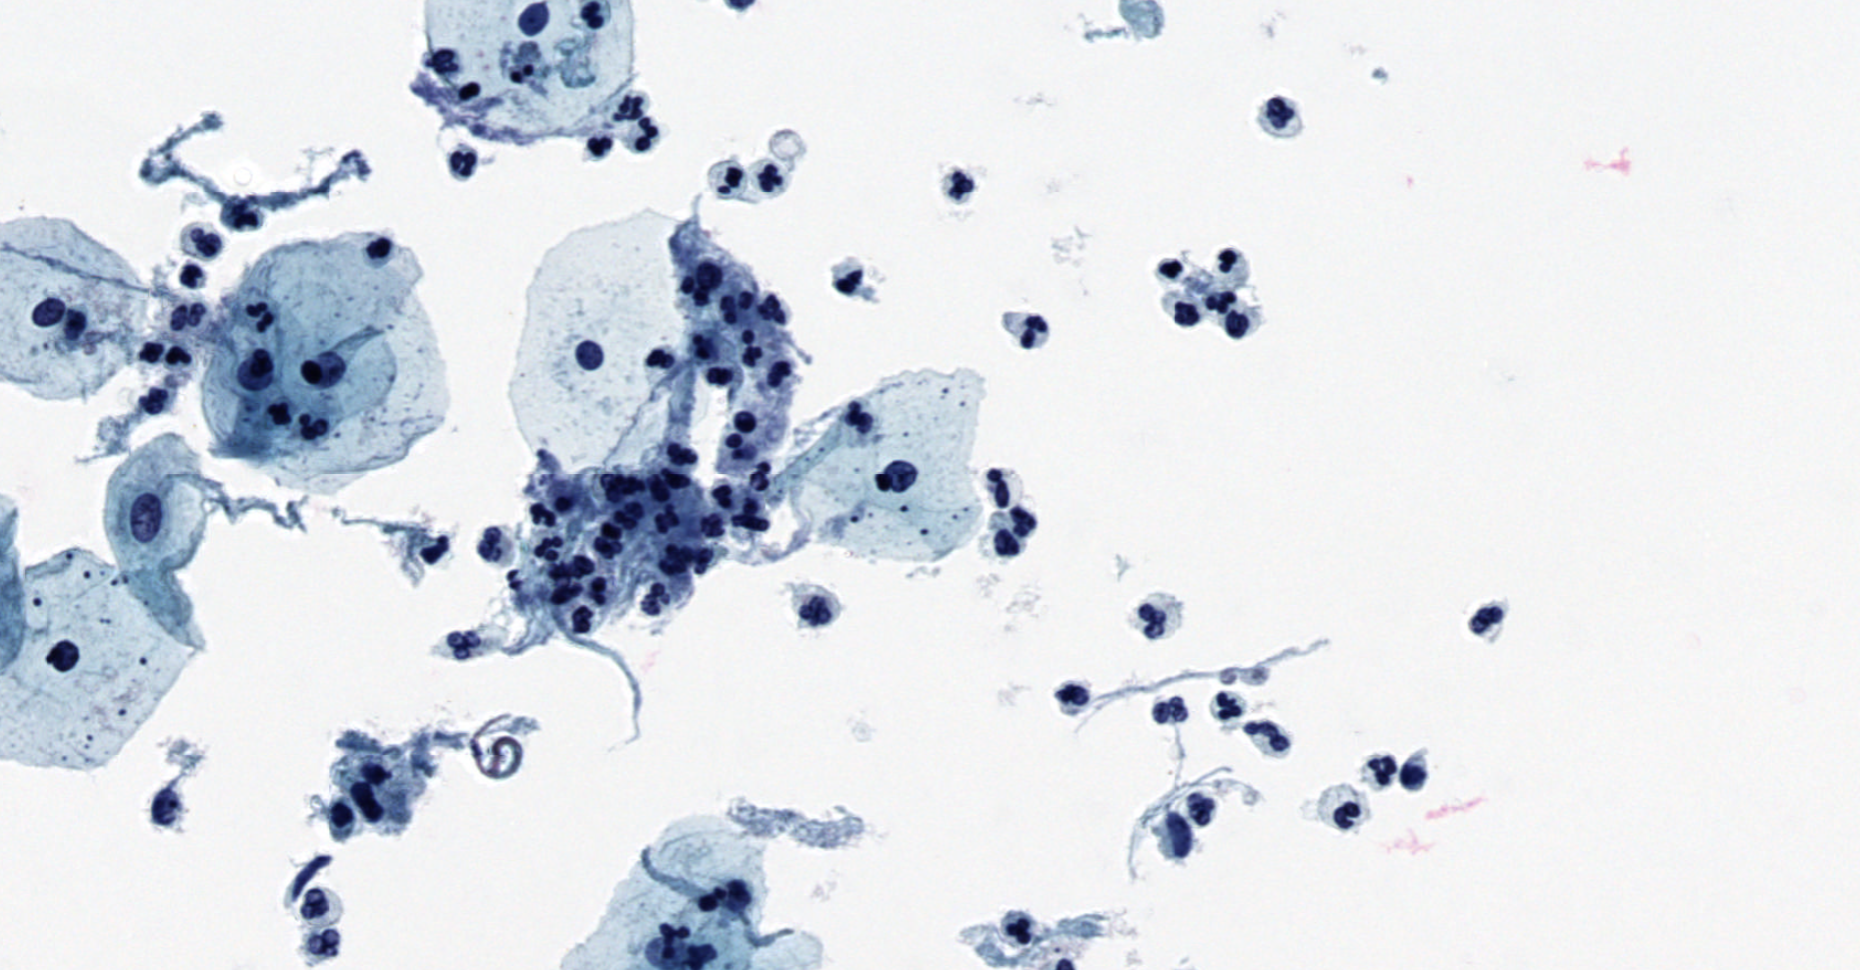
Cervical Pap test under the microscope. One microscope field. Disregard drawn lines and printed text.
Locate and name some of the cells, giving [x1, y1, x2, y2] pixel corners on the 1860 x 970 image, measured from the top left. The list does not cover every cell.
Intermediate squamous cell(s) at [0, 217, 450, 842]
Neutrophil(s) at [273, 884, 413, 970]
Intermediate squamous cell(s) at [393, 0, 745, 202]
Neutrophil(s) at [946, 150, 1018, 217]
Neutrophil(s) at [1060, 576, 1554, 906]
Neutrophil(s) at [1139, 66, 1431, 388]